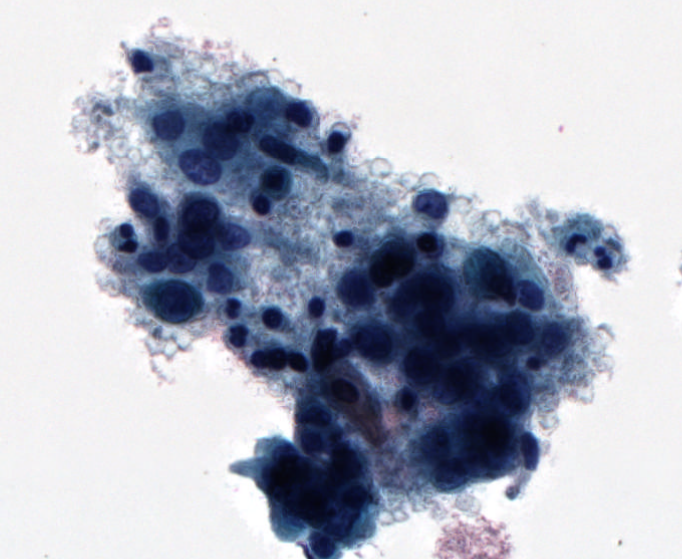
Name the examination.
Papanicolaou-stained cervical cytology.
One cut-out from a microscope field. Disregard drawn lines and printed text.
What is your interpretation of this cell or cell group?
This shows squamous cell carcinoma (SCC).